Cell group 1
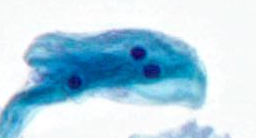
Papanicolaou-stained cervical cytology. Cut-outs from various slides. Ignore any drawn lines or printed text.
Seen here: intermediate squamous cell(s) (category: normal cellular component).
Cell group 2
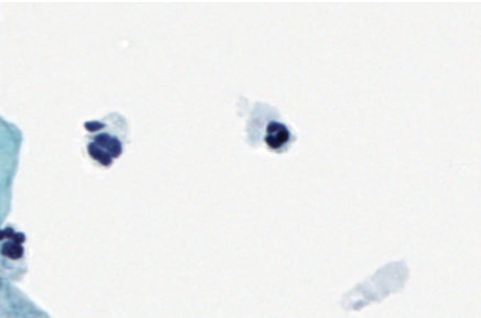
The finding here is polymorphonuclear neutrophil(s).
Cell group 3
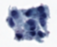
Seen here: squamous metaplasia (category: non-neoplastic finding).
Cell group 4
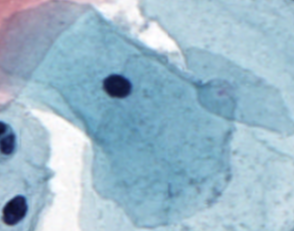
This shows superficial squamous cell(s).
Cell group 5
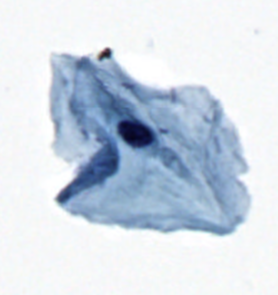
Read as superficial squamous cell(s).
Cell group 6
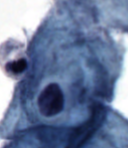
Intermediate squamous cell(s). Category: normal cellular component.
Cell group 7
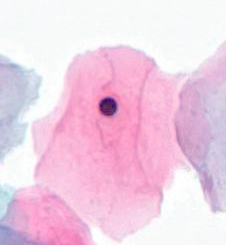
The finding here is superficial squamous cell(s).
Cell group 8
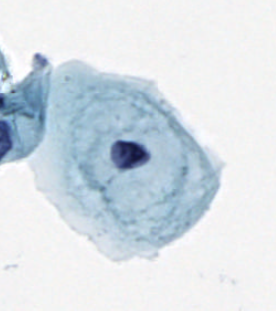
Intermediate squamous cell(s). Category: normal cellular component.